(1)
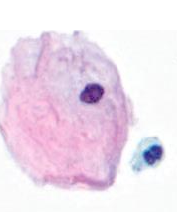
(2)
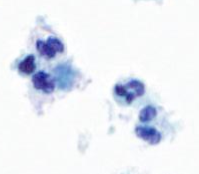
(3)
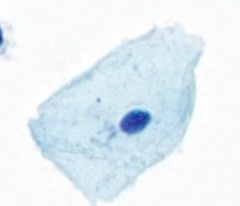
Papanicolaou-stained cervical cytology.
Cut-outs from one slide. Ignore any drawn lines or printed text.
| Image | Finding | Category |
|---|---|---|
| 1 | superficial squamous cell(s) | normal cellular component |
| 2 | polymorphonuclear neutrophil(s) | - |
| 3 | intermediate squamous cell(s) | normal cellular component |